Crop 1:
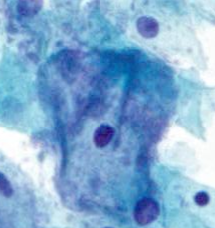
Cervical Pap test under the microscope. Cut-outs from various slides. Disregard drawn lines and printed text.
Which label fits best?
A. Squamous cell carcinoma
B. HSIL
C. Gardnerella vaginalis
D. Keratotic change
C. Gardnerella vaginalis
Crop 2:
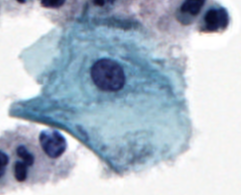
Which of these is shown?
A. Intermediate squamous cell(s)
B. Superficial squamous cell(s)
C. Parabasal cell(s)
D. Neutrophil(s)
A. Intermediate squamous cell(s)
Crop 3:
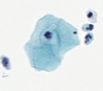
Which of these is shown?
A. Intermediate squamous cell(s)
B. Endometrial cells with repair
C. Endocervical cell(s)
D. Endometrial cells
A. Intermediate squamous cell(s)